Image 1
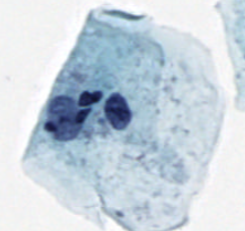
Gynecologic cytology (Pap test).
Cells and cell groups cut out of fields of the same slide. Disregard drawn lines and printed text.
Finding: intermediate squamous cell(s)
Category: normal cellular component
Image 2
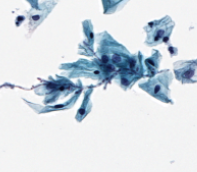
Finding: fungal organisms morphologically consistent with Candida spp.
Category: organism
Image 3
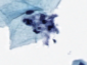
Finding: neutrophil(s)
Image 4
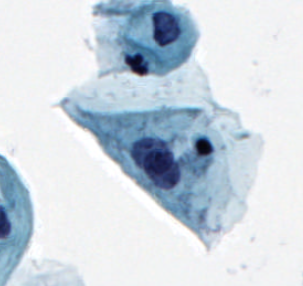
Finding: intermediate squamous cell(s)
Category: normal cellular component
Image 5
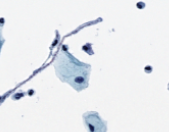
Finding: fungal organisms morphologically consistent with Candida spp.
Category: organism